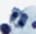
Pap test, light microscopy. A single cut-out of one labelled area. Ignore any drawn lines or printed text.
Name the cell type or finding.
Read as endocervical glandular cell(s).